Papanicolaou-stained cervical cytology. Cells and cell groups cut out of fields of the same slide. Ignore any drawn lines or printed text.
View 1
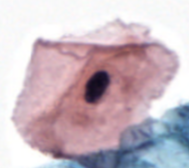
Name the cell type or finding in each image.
Interpretation: superficial squamous cell(s).
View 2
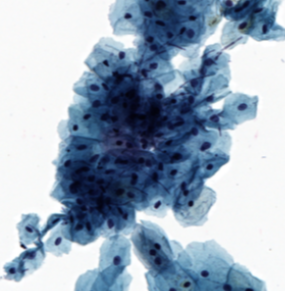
Read as Candida spp.
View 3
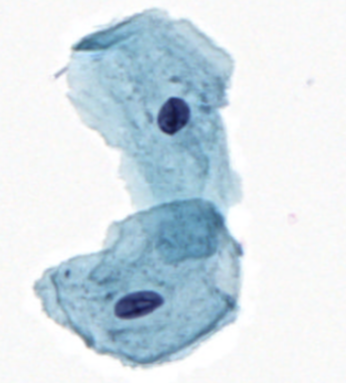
Interpretation: intermediate squamous cell(s).
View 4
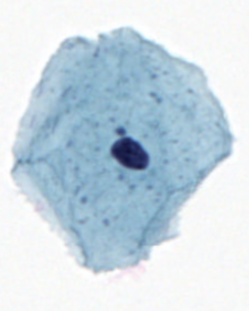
Seen here: intermediate squamous cell(s) (category: normal cellular component).
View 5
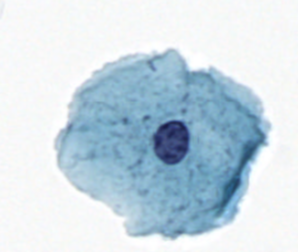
Seen here: Gardnerella vaginalis (category: organism).